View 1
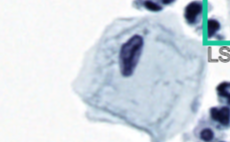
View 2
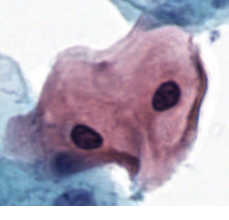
Cervical Pap test under the microscope.
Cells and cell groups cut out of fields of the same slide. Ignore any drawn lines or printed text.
View 1: intermediate squamous cell(s)
View 2: intermediate squamous cell(s)